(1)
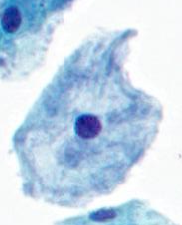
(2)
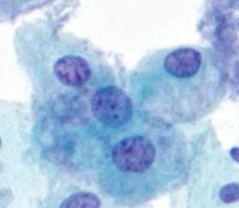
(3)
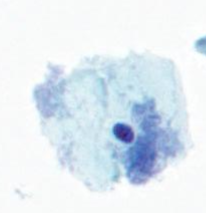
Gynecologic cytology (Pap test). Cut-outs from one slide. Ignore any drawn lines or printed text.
{"image_1": "Gardnerella vaginalis", "image_2": "squamous metaplasia", "image_3": "Gardnerella vaginalis"}